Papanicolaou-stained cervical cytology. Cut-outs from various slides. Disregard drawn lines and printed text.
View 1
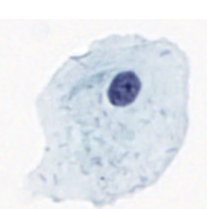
Read as intermediate squamous cell(s).
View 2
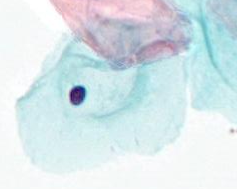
Seen here: superficial squamous cell(s) (category: normal cellular component).
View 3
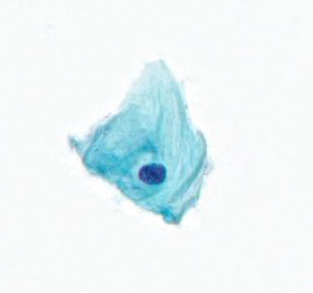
Read as intermediate squamous cell(s).